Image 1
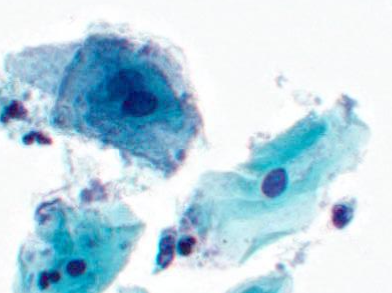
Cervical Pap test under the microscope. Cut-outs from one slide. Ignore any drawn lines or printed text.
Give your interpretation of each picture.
Read as shift in flora suggestive of bacterial vaginosis.
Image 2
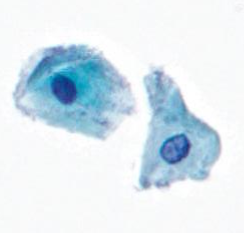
The finding here is squamous metaplasia.
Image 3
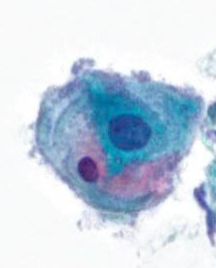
ASC-US.